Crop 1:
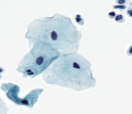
Gynecologic cytology (Pap test).
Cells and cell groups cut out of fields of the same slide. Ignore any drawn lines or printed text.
Interpretation: intermediate squamous cell(s).
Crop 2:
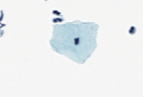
Read as intermediate squamous cell(s).
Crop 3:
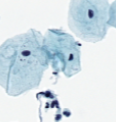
Interpretation: superficial squamous cell(s).
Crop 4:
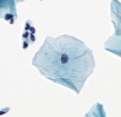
Seen here: intermediate squamous cell(s) (category: normal cellular component).
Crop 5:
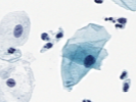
Intermediate squamous cell(s).
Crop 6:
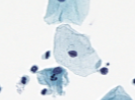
Intermediate squamous cell(s).